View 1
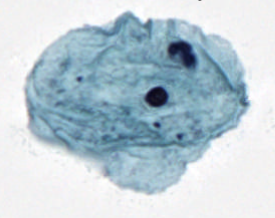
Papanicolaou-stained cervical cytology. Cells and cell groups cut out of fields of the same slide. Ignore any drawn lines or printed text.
{"finding": "superficial squamous cell(s)", "category": "normal cellular component"}
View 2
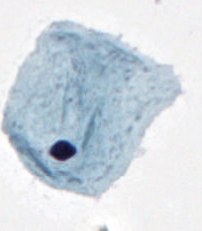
{"finding": "superficial squamous cell(s)", "category": "normal cellular component"}
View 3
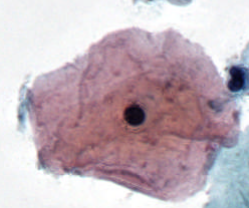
{"finding": "superficial squamous cell(s)", "category": "normal cellular component"}
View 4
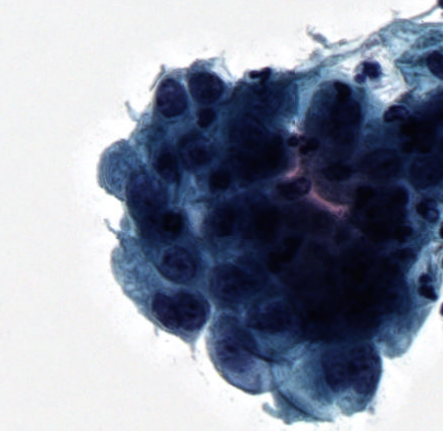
{"finding": "endocervical cell(s)", "category": "normal cellular component"}
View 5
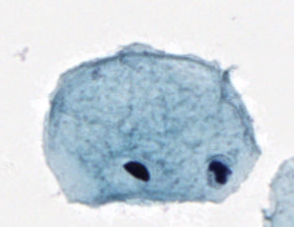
{"finding": "superficial squamous cell(s)", "category": "normal cellular component"}
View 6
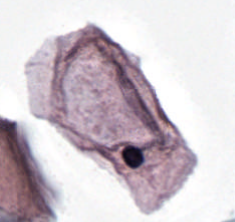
{"finding": "superficial squamous cell(s)", "category": "normal cellular component"}
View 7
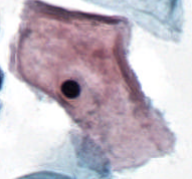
{"finding": "superficial squamous cell(s)", "category": "normal cellular component"}
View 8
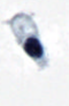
{"finding": "endocervical cell(s)", "category": "normal cellular component"}